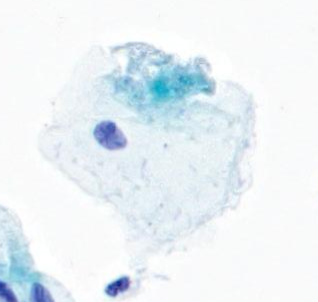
Cervical cytology, Papanicolaou stain.
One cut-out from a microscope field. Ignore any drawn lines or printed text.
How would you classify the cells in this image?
Seen here: intermediate squamous cell(s) (category: normal cellular component).